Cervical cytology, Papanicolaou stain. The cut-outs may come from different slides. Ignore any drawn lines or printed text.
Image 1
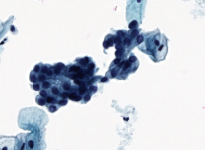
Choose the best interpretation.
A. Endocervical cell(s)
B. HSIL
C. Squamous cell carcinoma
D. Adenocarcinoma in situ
A. Endocervical cell(s)
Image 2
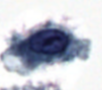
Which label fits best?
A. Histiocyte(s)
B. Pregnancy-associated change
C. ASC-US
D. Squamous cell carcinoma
A. Histiocyte(s)